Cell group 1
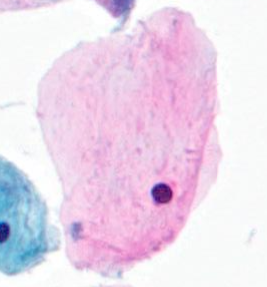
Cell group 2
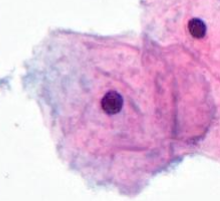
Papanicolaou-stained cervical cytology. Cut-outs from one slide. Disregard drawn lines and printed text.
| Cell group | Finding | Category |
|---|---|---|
| 1 | superficial squamous cell(s) | normal cellular component |
| 2 | superficial squamous cell(s) | normal cellular component |